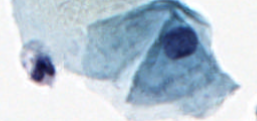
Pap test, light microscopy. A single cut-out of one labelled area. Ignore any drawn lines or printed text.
Intermediate squamous cell(s). Category: normal cellular component.